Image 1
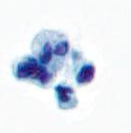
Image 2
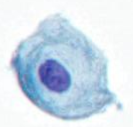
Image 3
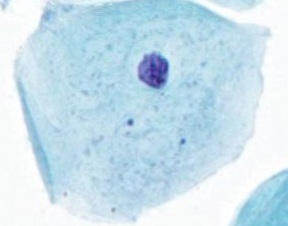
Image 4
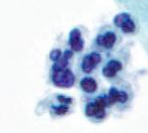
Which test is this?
Cervical Pap test under the microscope.
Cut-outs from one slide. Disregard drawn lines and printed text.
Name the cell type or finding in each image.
Image 1: neutrophil(s)
Image 2: parabasal cell(s)
Image 3: intermediate squamous cell(s)
Image 4: neutrophil(s)